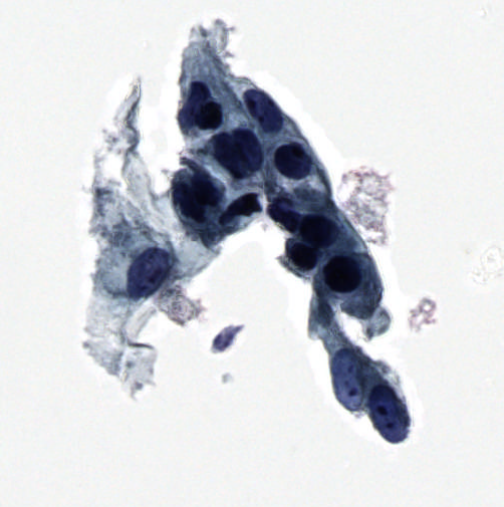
Gynecologic cytology (Pap test).
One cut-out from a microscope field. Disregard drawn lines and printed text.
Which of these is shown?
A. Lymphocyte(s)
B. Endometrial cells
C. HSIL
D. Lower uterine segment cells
C. HSIL